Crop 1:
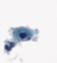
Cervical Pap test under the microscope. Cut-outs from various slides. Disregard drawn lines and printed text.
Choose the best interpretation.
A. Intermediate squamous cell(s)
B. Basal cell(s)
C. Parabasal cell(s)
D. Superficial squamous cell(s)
C. Parabasal cell(s)
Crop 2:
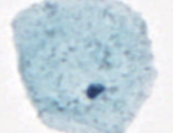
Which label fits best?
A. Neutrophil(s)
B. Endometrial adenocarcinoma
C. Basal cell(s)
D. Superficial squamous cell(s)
D. Superficial squamous cell(s)
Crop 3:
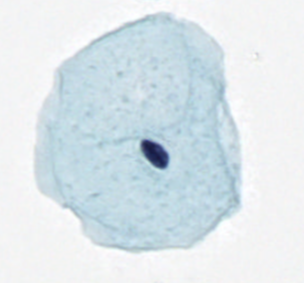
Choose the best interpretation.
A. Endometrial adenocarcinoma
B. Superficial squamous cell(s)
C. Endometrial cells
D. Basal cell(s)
B. Superficial squamous cell(s)